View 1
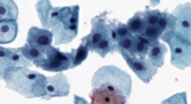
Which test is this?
Pap test, light microscopy.
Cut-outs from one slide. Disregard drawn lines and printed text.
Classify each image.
Seen here: squamous metaplasia (category: non-neoplastic finding).
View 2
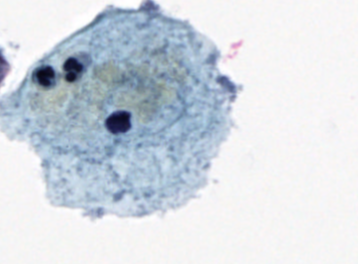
Interpretation: superficial squamous cell(s).
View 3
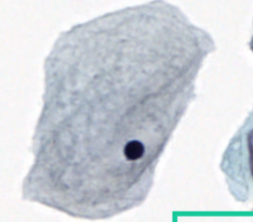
Interpretation: superficial squamous cell(s).
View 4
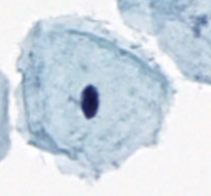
This shows superficial squamous cell(s).
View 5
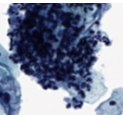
The finding here is polymorphonuclear neutrophil(s).